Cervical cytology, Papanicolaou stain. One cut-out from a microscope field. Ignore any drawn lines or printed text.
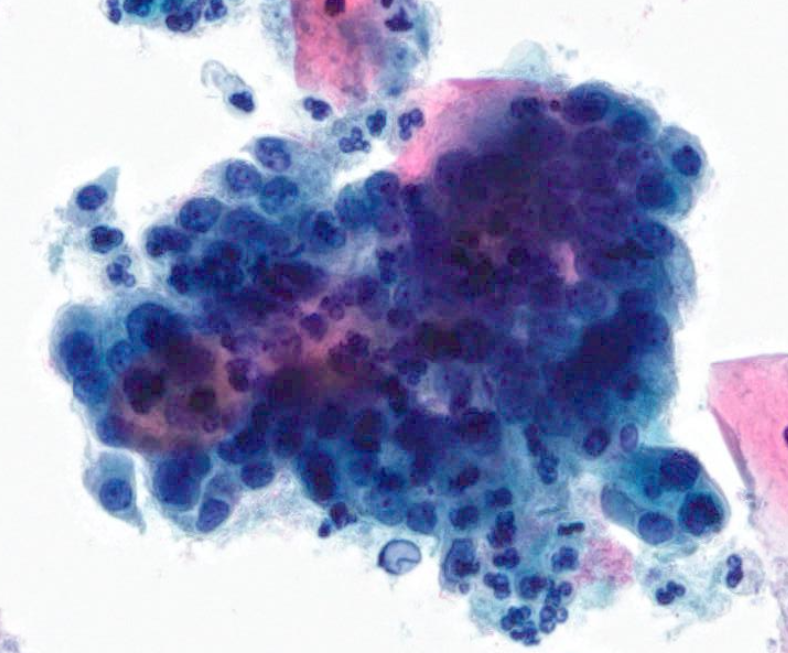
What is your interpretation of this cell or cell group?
Seen here: endocervical cell(s) (category: normal cellular component).